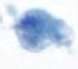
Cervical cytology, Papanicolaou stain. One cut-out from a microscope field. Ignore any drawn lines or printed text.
Interpretation: Trichomonas vaginalis.